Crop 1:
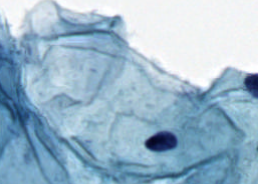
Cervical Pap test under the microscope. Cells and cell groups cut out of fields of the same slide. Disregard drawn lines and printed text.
Intermediate squamous cell(s). Category: normal cellular component.
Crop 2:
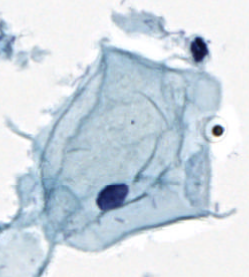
This shows intermediate squamous cell(s).
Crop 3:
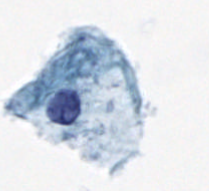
The finding here is intermediate squamous cell(s).
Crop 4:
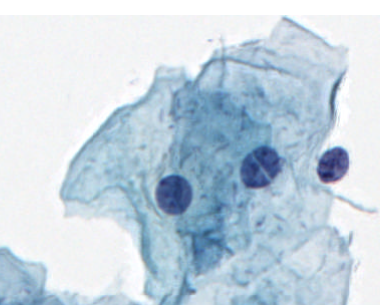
Intermediate squamous cell(s). Category: normal cellular component.
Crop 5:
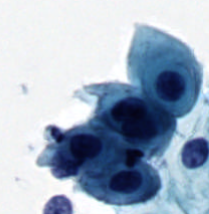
The finding here is squamous metaplasia.
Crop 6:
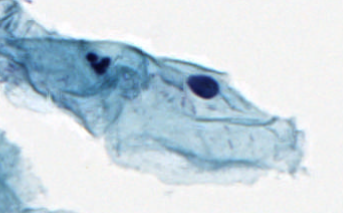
Intermediate squamous cell(s).
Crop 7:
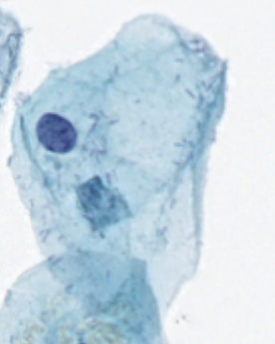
Interpretation: intermediate squamous cell(s).
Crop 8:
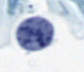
Read as lymphocyte(s).